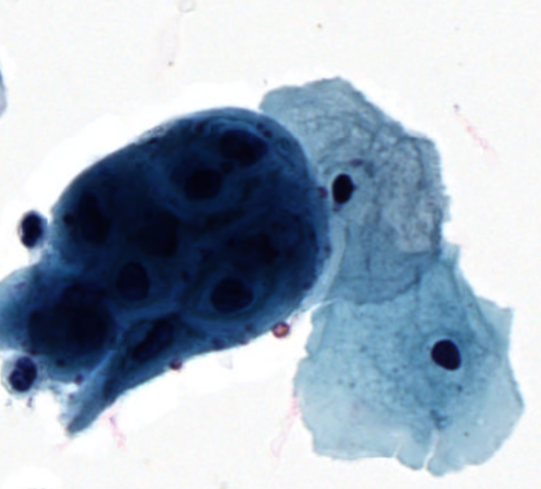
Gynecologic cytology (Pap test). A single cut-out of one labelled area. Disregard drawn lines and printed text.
The finding here is squamous metaplasia.